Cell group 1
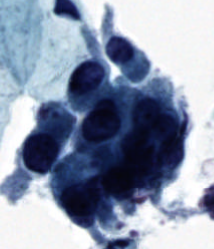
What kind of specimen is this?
Pap test, light microscopy.
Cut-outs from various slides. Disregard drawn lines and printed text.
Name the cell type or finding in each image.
Parabasal cell(s).
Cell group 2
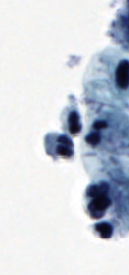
Polymorphonuclear neutrophil(s).